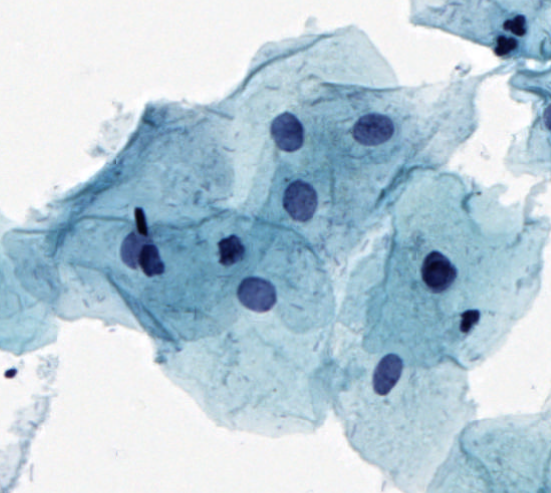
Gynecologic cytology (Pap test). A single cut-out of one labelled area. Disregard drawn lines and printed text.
Seen here: intermediate squamous cell(s) (category: normal cellular component).